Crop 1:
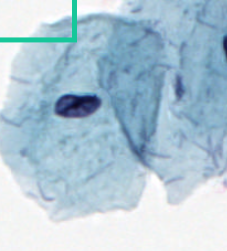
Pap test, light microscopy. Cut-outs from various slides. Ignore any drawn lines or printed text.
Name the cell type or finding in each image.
Read as intermediate squamous cell(s).
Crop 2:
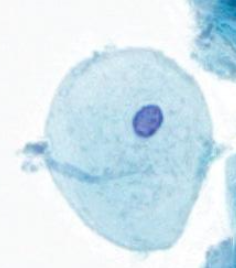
Intermediate squamous cell(s).
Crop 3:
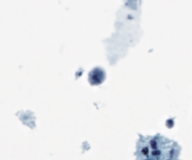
Seen here: Trichomonas vaginalis (category: organism).
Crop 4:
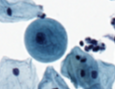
This shows squamous metaplasia.
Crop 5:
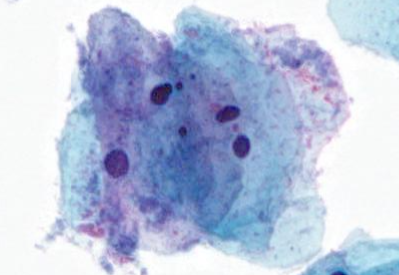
Read as Gardnerella vaginalis (shift in flora suggestive of bacterial vaginosis).